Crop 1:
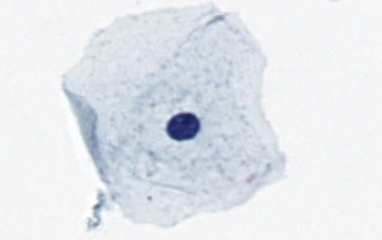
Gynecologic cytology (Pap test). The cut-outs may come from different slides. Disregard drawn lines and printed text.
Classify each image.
Intermediate squamous cell(s). Category: normal cellular component.
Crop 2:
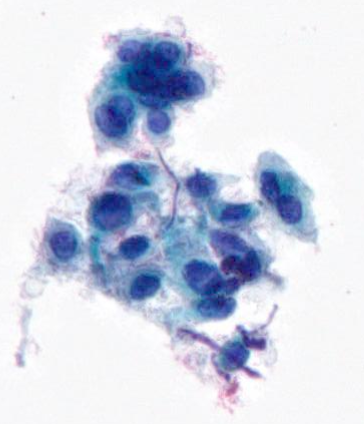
Interpretation: high-grade squamous intraepithelial lesion (HSIL).
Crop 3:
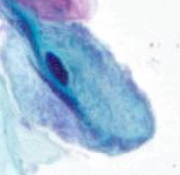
The finding here is superficial squamous cell(s).
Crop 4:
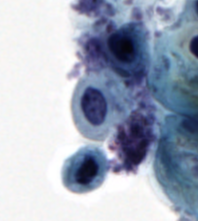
Read as atypical squamous cells, cannot exclude HSIL (ASC-H).